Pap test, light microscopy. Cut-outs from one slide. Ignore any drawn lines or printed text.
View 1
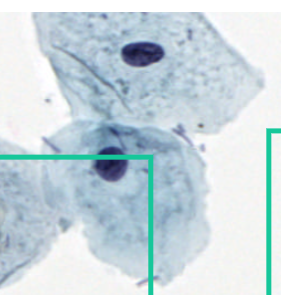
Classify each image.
Intermediate squamous cell(s). Category: normal cellular component.
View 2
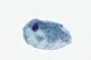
Intermediate squamous cell(s).
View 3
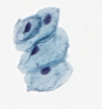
Seen here: intermediate squamous cell(s) (category: normal cellular component).
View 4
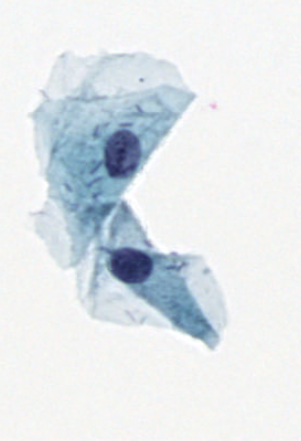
Seen here: intermediate squamous cell(s) (category: normal cellular component).
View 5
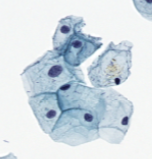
This shows intermediate squamous cell(s).
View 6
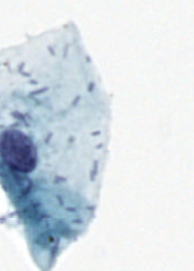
Seen here: intermediate squamous cell(s) (category: normal cellular component).
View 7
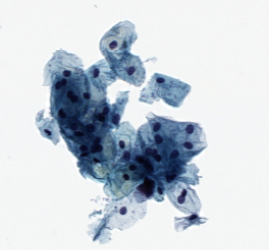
Intermediate squamous cell(s). Category: normal cellular component.
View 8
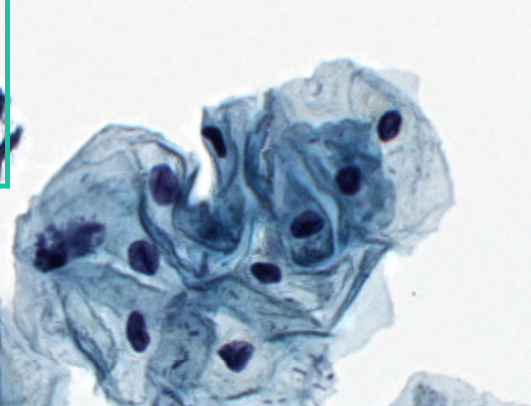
This shows intermediate squamous cell(s).